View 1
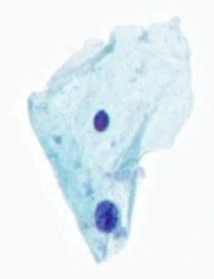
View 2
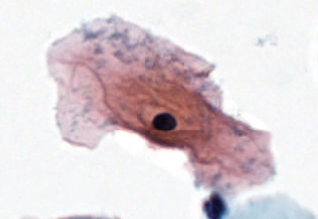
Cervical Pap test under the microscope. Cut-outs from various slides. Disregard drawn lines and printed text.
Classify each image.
View 1: intermediate squamous cell(s)
View 2: superficial squamous cell(s)